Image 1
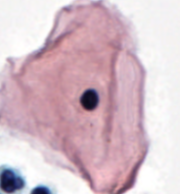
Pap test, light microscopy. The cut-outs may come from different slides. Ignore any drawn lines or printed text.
Interpretation: superficial squamous cell(s).
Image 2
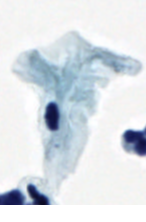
Seen here: superficial squamous cell(s) (category: normal cellular component).